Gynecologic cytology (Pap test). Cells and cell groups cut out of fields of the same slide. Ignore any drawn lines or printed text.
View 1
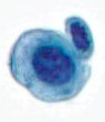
Finding: high-grade squamous intraepithelial lesion (HSIL)
Category: epithelial cell abnormality, squamous
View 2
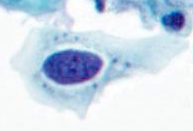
Finding: high-grade squamous intraepithelial lesion (HSIL)
Category: epithelial cell abnormality, squamous